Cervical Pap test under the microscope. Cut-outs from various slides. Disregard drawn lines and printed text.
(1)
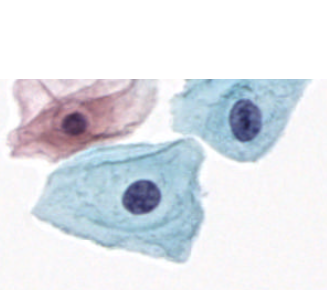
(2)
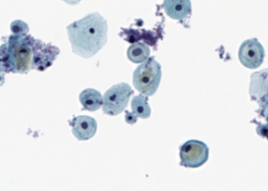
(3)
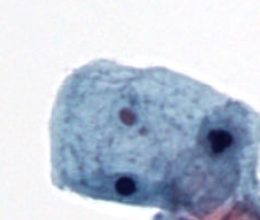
Image 1: intermediate squamous cell(s)
Image 2: parabasal cell(s)
Image 3: superficial squamous cell(s)